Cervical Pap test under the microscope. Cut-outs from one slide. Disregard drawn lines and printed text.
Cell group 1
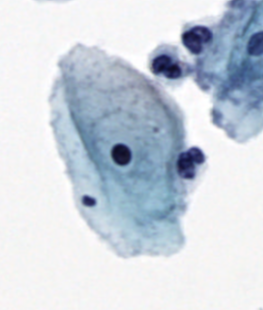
The finding here is superficial squamous cell(s).
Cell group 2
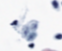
Trichomonas vaginalis.
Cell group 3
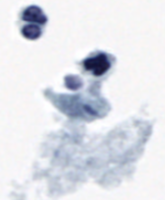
Seen here: Trichomonas vaginalis (category: organism).
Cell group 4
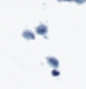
Seen here: Trichomonas vaginalis (category: organism).
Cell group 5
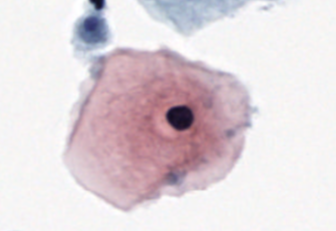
Superficial squamous cell(s). Category: normal cellular component.